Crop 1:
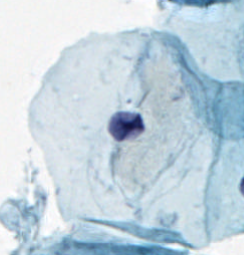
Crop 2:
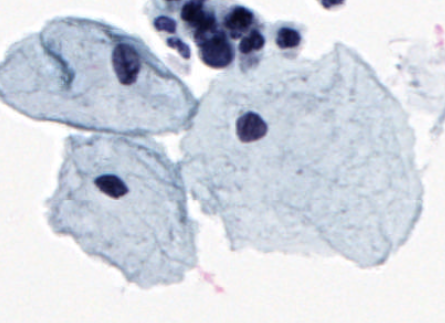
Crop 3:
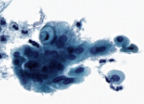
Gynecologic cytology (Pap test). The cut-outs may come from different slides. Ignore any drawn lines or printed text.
Crop 1: intermediate squamous cell(s)
Crop 2: intermediate squamous cell(s)
Crop 3: parabasal cell(s)